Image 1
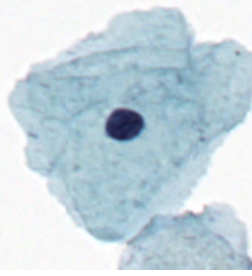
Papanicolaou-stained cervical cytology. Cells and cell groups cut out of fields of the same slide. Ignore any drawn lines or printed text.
Read as intermediate squamous cell(s).
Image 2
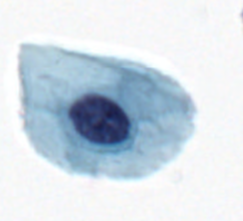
Read as intermediate squamous cell(s).
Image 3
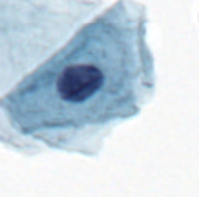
Intermediate squamous cell(s).
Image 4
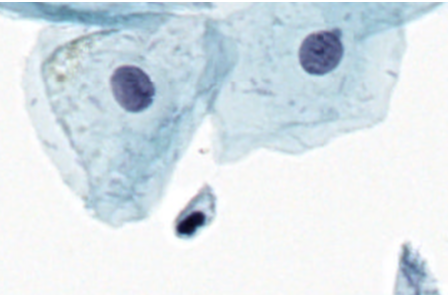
This shows intermediate squamous cell(s).